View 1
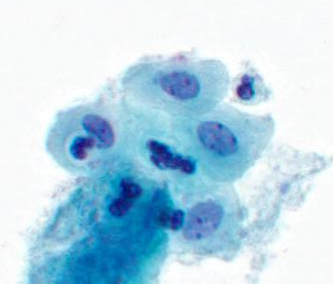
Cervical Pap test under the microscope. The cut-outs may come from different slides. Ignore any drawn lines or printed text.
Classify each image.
Read as squamous metaplasia.
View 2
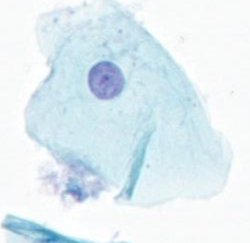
Read as intermediate squamous cell(s).
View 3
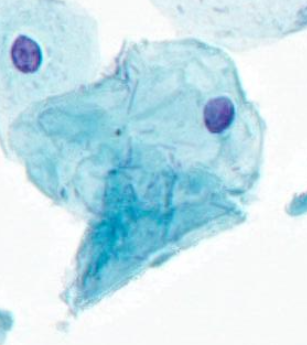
Interpretation: superficial squamous cell(s).
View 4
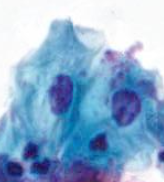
ASC-US.
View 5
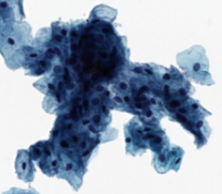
This shows intermediate squamous cell(s).